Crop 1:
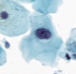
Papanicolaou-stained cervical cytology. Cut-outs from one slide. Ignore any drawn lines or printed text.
ASC-US. Category: epithelial cell abnormality, squamous.
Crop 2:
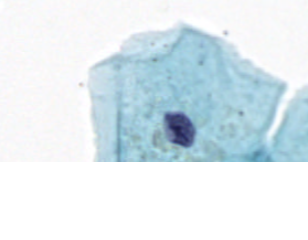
Read as intermediate squamous cell(s).
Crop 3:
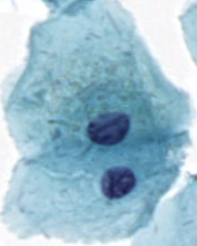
Read as intermediate squamous cell(s).